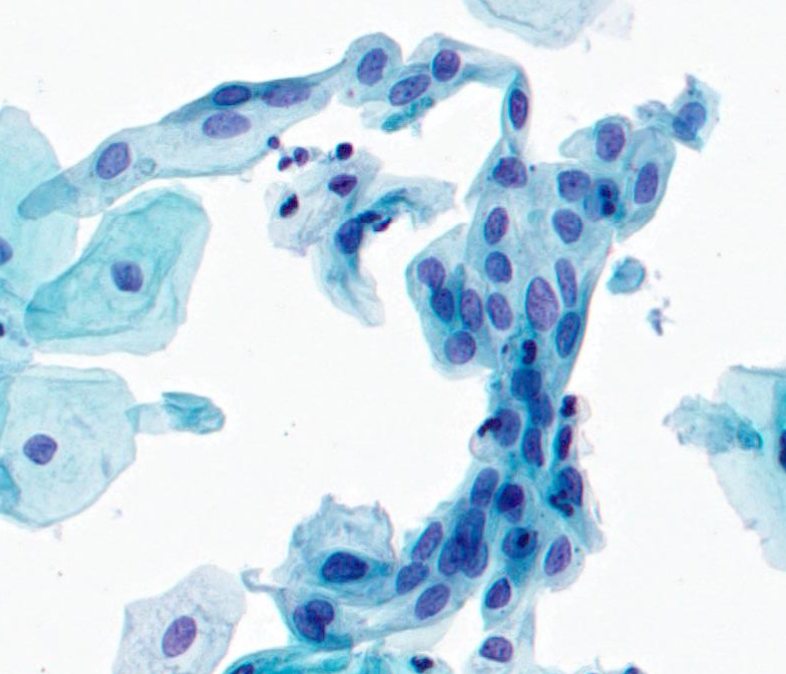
Papanicolaou-stained cervical cytology.
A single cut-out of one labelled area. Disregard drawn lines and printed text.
Squamous metaplasia.